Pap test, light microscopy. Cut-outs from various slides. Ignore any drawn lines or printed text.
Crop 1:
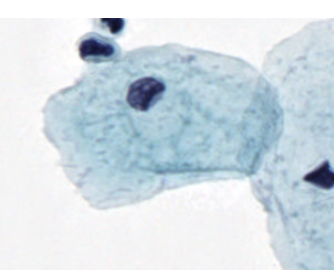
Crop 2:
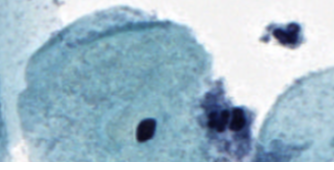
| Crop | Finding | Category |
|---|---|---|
| 1 | intermediate squamous cell(s) | normal cellular component |
| 2 | superficial squamous cell(s) | normal cellular component |